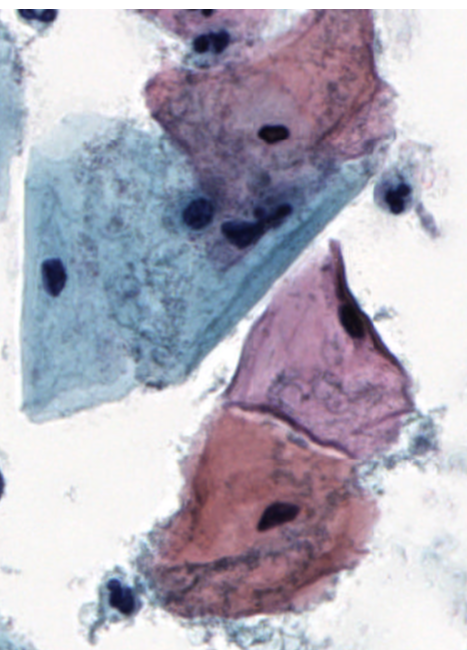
Papanicolaou-stained cervical cytology.
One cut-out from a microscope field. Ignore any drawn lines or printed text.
Read as superficial squamous cell(s).